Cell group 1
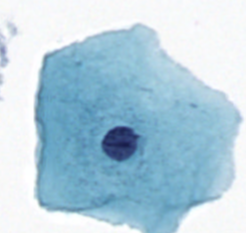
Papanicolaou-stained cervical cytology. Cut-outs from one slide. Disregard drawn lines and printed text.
Intermediate squamous cell(s).
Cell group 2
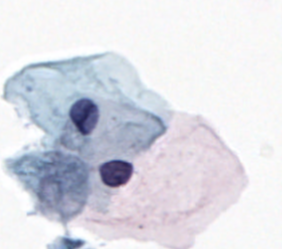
Interpretation: intermediate squamous cell(s).
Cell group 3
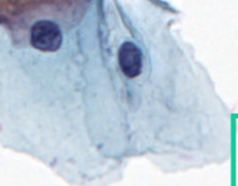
The finding here is intermediate squamous cell(s).